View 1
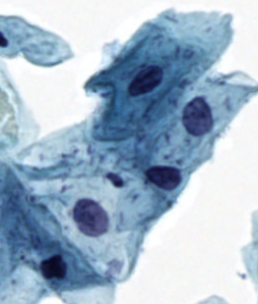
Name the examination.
Gynecologic cytology (Pap test).
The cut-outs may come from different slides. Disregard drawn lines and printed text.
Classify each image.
Interpretation: ASC-US.
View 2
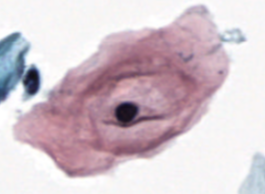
This shows superficial squamous cell(s).
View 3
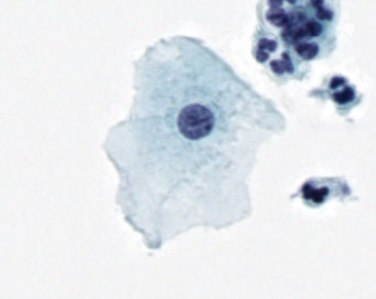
Read as intermediate squamous cell(s).
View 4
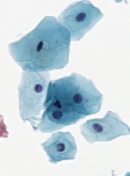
Interpretation: intermediate squamous cell(s).
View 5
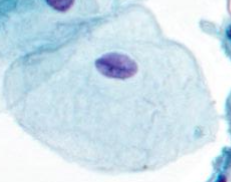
Seen here: intermediate squamous cell(s) (category: normal cellular component).